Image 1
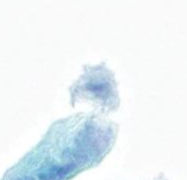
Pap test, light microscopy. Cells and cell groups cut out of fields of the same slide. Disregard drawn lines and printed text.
Trichomonas vaginalis.
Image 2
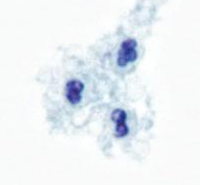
This shows neutrophil(s).
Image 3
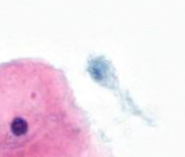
The finding here is Trichomonas vaginalis.
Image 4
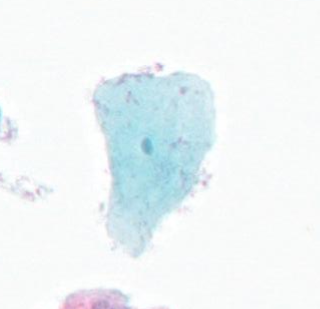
Superficial squamous cell(s). Category: normal cellular component.
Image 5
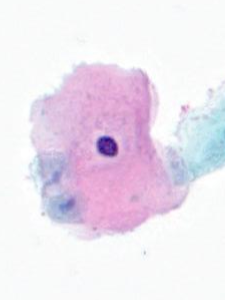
Seen here: superficial squamous cell(s) (category: normal cellular component).
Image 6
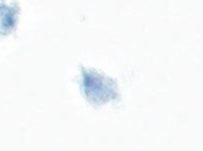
Interpretation: Trichomonas vaginalis.
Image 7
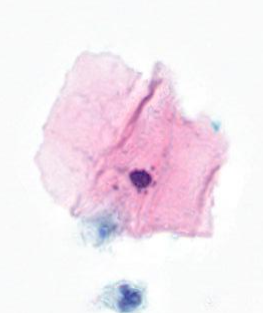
Trichomonas vaginalis. Category: organism.
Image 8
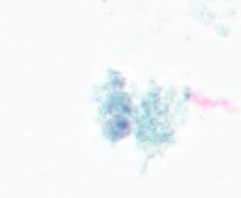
Trichomonas vaginalis. Category: organism.